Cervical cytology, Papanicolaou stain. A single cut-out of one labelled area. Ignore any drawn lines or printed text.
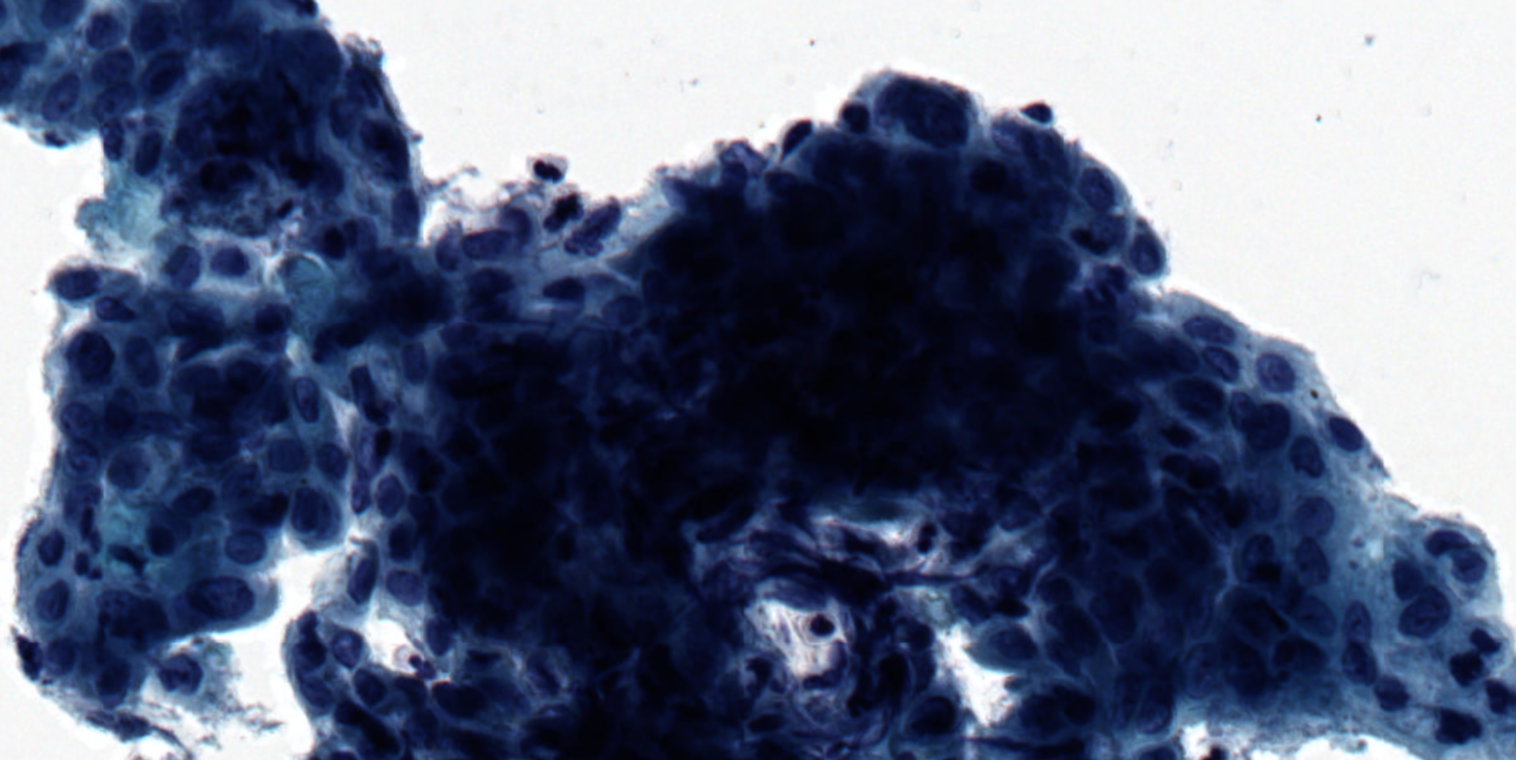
Interpretation: high-grade squamous intraepithelial lesion (HSIL).